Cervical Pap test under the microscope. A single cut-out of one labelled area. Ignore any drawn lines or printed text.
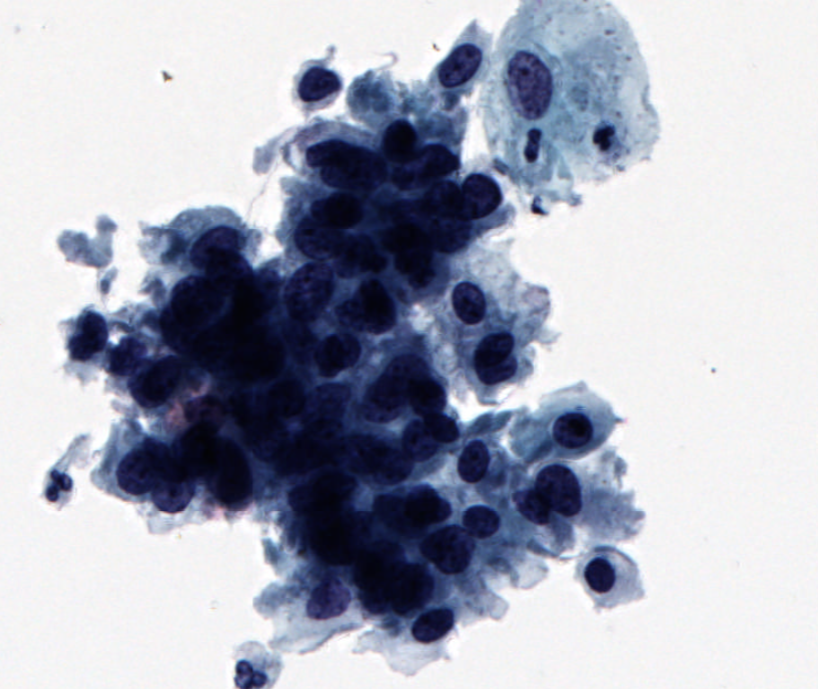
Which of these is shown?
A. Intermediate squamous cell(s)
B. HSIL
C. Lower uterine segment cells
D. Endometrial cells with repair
B. HSIL